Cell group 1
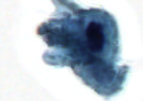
Cervical Pap test under the microscope.
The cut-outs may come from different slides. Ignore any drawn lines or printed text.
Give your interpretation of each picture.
Intermediate squamous cell(s).
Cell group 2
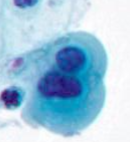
Read as parabasal cell(s).
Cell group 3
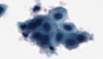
This shows parabasal cell(s).
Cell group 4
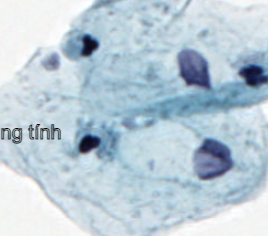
Seen here: intermediate squamous cell(s) (category: normal cellular component).